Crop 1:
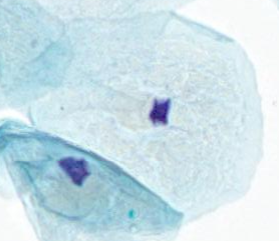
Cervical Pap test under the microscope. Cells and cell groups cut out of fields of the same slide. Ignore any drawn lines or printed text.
Seen here: superficial squamous cell(s) (category: normal cellular component).
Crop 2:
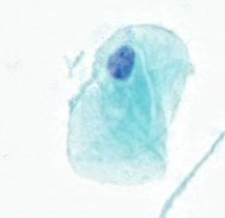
The finding here is intermediate squamous cell(s).
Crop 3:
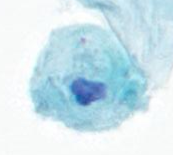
Seen here: squamous metaplasia (category: non-neoplastic finding).
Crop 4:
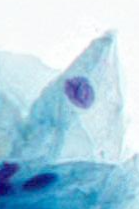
Intermediate squamous cell(s). Category: normal cellular component.
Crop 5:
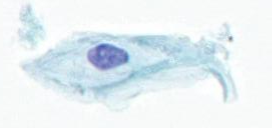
Atypical squamous cells of undetermined significance (ASC-US).
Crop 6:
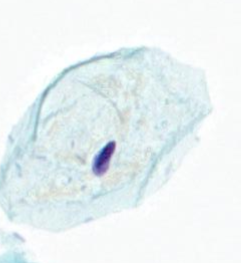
Superficial squamous cell(s).